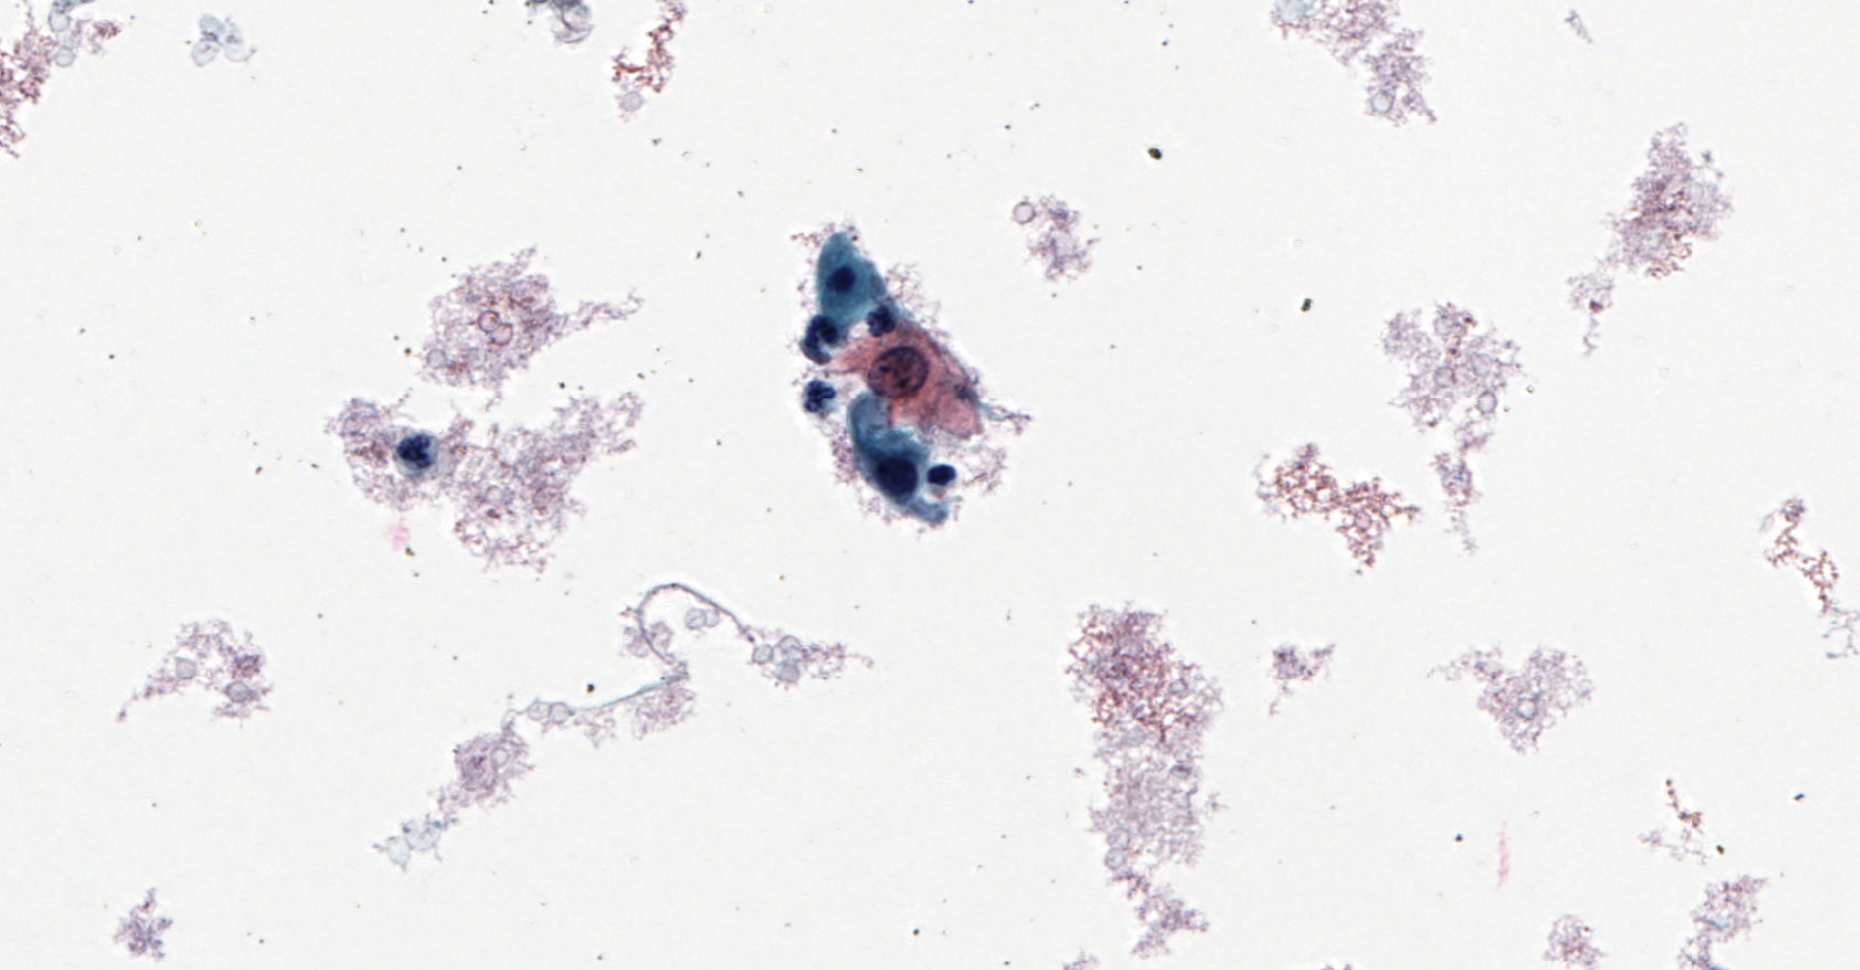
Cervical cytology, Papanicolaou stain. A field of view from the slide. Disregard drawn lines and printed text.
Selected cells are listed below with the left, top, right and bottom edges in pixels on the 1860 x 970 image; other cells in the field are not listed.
1. Neutrophil(s): left=271, top=371, right=504, bottom=556
2. Squamous cell carcinoma (SCC): left=642, top=183, right=1190, bottom=595